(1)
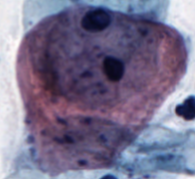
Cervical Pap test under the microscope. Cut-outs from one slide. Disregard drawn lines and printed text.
The finding here is superficial squamous cell(s).
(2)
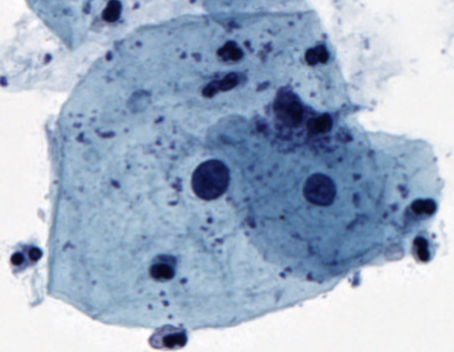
This shows keratotic change.
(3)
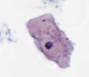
Seen here: superficial squamous cell(s) (category: normal cellular component).
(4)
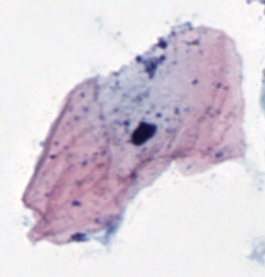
Seen here: superficial squamous cell(s) (category: normal cellular component).
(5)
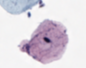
Superficial squamous cell(s). Category: normal cellular component.